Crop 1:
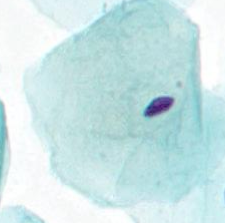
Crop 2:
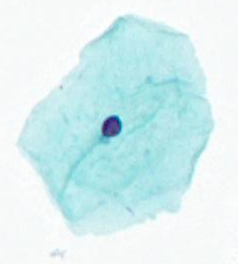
Cervical Pap test under the microscope.
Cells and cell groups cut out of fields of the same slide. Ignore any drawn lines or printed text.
Crop 1: superficial squamous cell(s)
Crop 2: superficial squamous cell(s)